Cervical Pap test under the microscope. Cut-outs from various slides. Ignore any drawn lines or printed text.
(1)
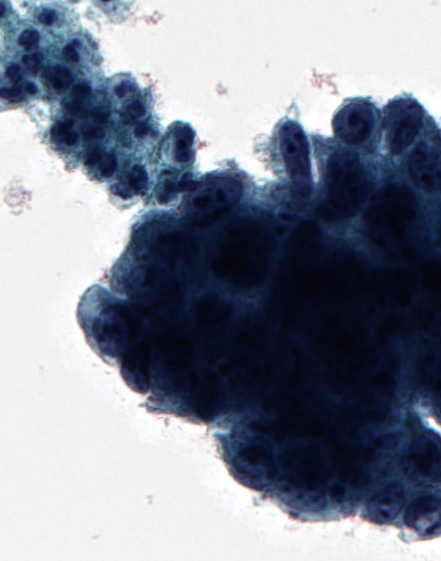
{"finding": "HSIL", "category": "epithelial cell abnormality, squamous"}
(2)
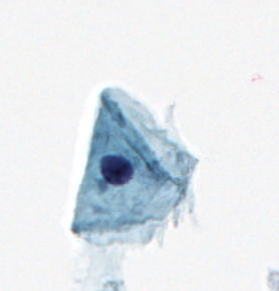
{"finding": "intermediate squamous cell(s)", "category": "normal cellular component"}